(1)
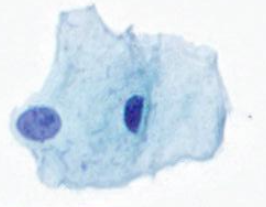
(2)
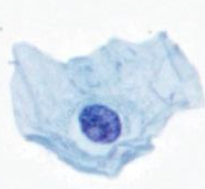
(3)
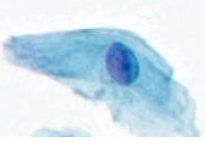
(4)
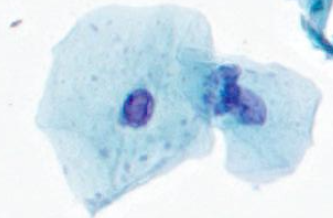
Pap test, light microscopy.
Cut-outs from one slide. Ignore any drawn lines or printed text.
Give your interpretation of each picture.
Image 1: intermediate squamous cell(s)
Image 2: intermediate squamous cell(s)
Image 3: intermediate squamous cell(s)
Image 4: intermediate squamous cell(s)